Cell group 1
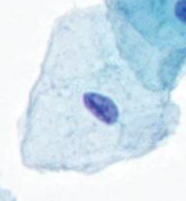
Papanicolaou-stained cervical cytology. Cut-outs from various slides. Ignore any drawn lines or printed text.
Finding: intermediate squamous cell(s)
Category: normal cellular component
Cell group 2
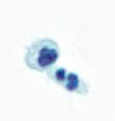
Finding: polymorphonuclear neutrophil(s)
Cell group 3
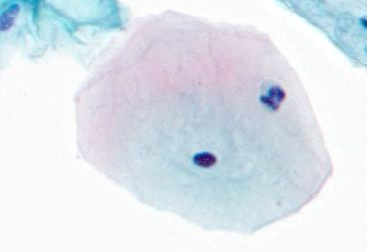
Finding: superficial squamous cell(s)
Category: normal cellular component
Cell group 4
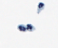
Finding: polymorphonuclear neutrophil(s)
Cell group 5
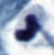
Finding: polymorphonuclear neutrophil(s)
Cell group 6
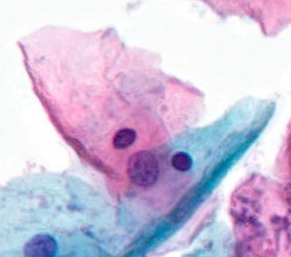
Finding: superficial squamous cell(s)
Category: normal cellular component
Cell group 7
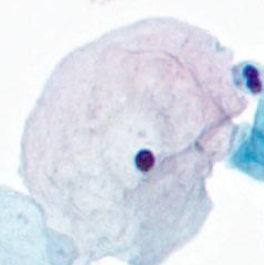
Finding: superficial squamous cell(s)
Category: normal cellular component
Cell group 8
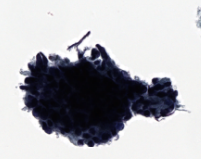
Finding: high-grade squamous intraepithelial lesion (HSIL)
Category: epithelial cell abnormality, squamous